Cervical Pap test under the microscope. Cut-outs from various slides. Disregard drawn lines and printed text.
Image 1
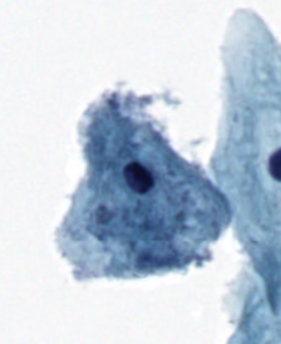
Seen here: shift in flora suggestive of bacterial vaginosis (category: organism).
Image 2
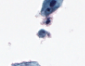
The finding here is Trichomonas vaginalis.
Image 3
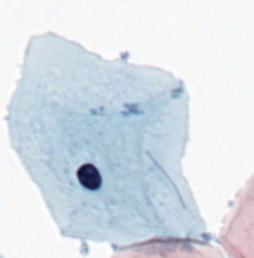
Intermediate squamous cell(s). Category: normal cellular component.
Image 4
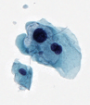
Low-grade squamous intraepithelial lesion (LSIL).
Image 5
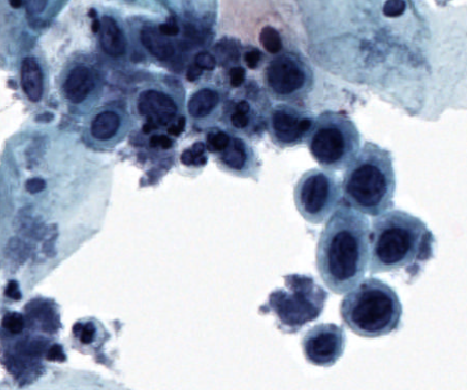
High-grade squamous intraepithelial lesion (HSIL). Category: epithelial cell abnormality, squamous.